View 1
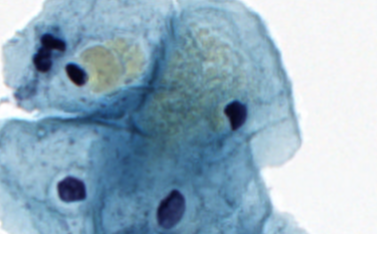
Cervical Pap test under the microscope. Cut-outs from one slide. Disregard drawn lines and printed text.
Finding: intermediate squamous cell(s)
Category: normal cellular component
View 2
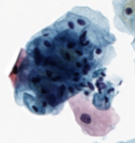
Finding: atypical squamous cells of undetermined significance (ASC-US)
Category: epithelial cell abnormality, squamous
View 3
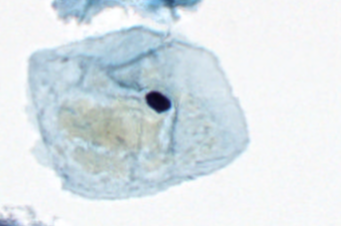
Finding: superficial squamous cell(s)
Category: normal cellular component
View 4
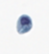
Finding: squamous metaplasia
Category: non-neoplastic finding